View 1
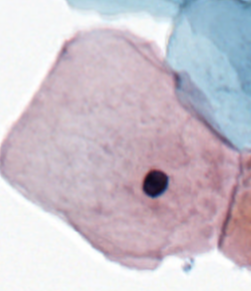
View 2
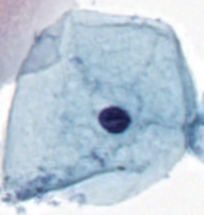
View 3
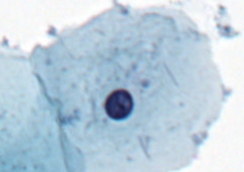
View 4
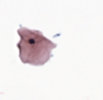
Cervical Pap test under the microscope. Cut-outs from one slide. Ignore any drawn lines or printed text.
View 1: superficial squamous cell(s)
View 2: intermediate squamous cell(s)
View 3: intermediate squamous cell(s)
View 4: superficial squamous cell(s)